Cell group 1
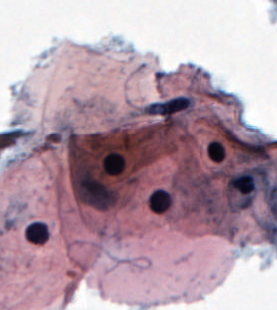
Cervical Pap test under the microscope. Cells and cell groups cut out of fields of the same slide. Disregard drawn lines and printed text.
The finding here is superficial squamous cell(s).
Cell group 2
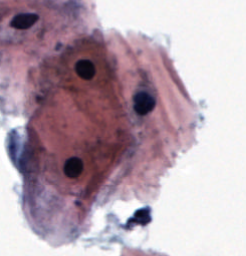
Interpretation: superficial squamous cell(s).
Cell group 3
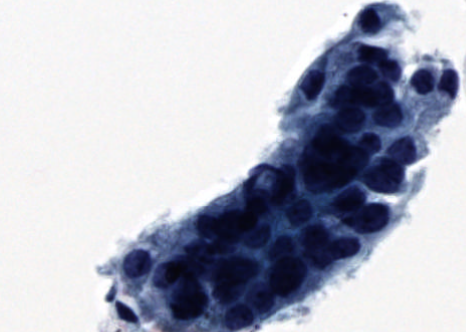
The finding here is endocervical cell(s).
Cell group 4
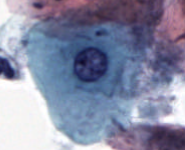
The finding here is intermediate squamous cell(s).
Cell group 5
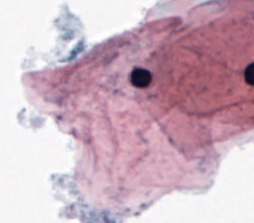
Seen here: superficial squamous cell(s) (category: normal cellular component).
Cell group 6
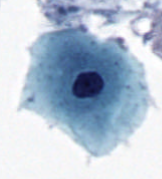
Interpretation: intermediate squamous cell(s).